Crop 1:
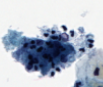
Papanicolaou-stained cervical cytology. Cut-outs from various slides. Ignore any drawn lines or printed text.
Polymorphonuclear neutrophil(s).
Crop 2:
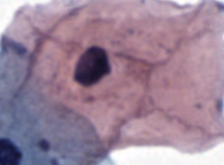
Read as superficial squamous cell(s).
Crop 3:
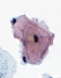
Seen here: superficial squamous cell(s) (category: normal cellular component).
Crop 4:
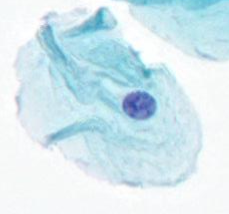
Intermediate squamous cell(s). Category: normal cellular component.
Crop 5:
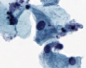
Intermediate squamous cell(s). Category: normal cellular component.
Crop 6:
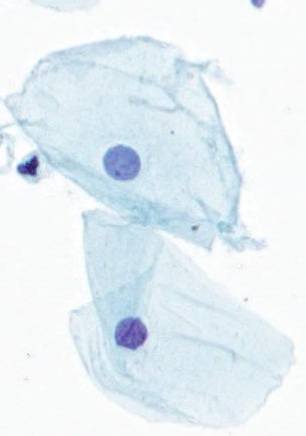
Read as intermediate squamous cell(s).